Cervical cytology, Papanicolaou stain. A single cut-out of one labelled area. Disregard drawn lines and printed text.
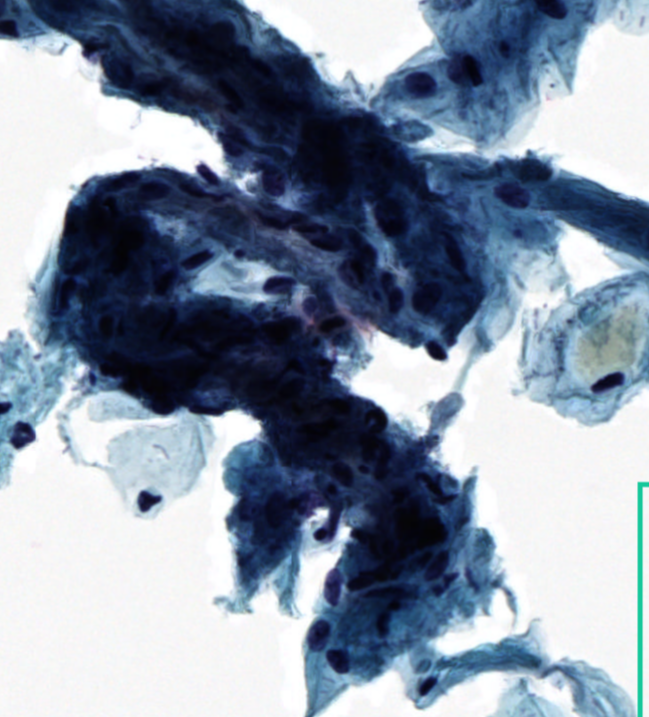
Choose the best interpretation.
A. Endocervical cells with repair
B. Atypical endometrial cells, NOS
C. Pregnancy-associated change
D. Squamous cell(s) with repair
D. Squamous cell(s) with repair